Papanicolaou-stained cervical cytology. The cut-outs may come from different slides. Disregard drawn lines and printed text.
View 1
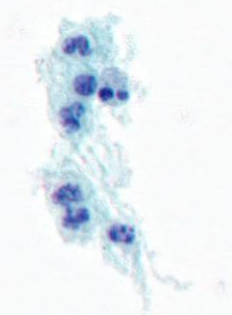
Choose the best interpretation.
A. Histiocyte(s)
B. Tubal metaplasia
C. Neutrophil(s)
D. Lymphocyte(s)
C. Neutrophil(s)
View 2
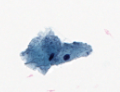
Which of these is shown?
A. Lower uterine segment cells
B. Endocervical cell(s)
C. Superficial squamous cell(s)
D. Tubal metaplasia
C. Superficial squamous cell(s)